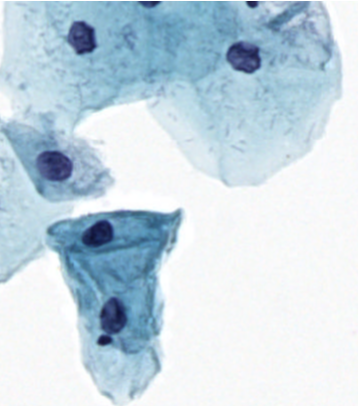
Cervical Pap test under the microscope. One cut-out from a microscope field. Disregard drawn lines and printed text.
{"finding": "intermediate squamous cell(s)", "category": "normal cellular component"}